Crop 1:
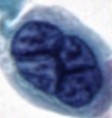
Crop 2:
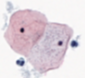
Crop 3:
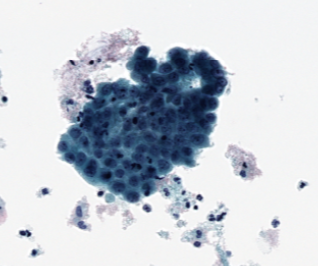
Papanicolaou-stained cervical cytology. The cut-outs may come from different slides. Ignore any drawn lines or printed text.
{"crop_1": "HSV-infected cell(s)", "crop_2": "superficial squamous cell(s)", "crop_3": "endocervical cell(s)"}